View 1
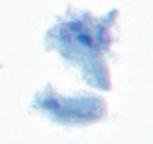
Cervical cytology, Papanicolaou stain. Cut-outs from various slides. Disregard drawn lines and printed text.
Trichomonas vaginalis.
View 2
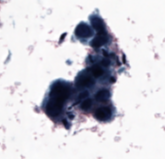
HSV-infected cell(s). Category: organism.
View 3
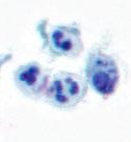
Interpretation: polymorphonuclear neutrophil(s).
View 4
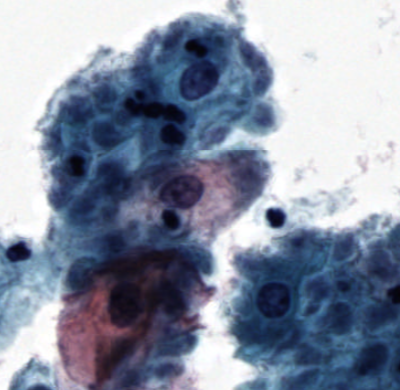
This shows squamous cell(s) with repair.
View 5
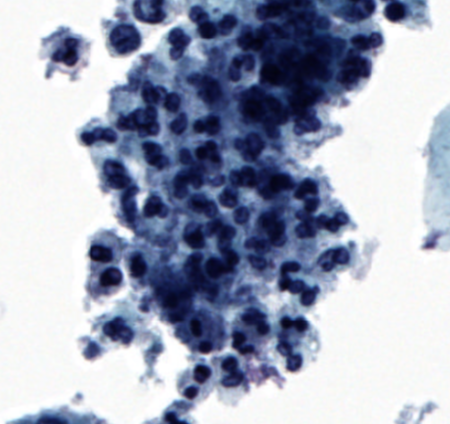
Polymorphonuclear neutrophil(s).
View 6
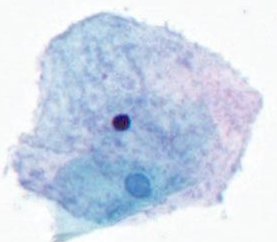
Shift in flora suggestive of bacterial vaginosis.
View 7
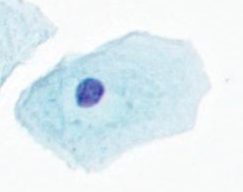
Intermediate squamous cell(s).
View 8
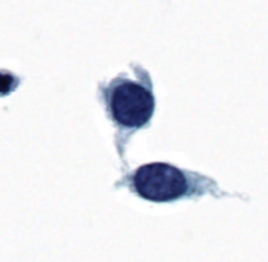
Endocervical glandular cell(s). Category: normal cellular component.